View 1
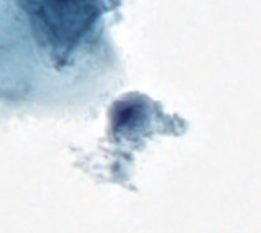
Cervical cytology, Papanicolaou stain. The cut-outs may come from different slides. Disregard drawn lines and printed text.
{"finding": "Trichomonas vaginalis", "category": "organism"}
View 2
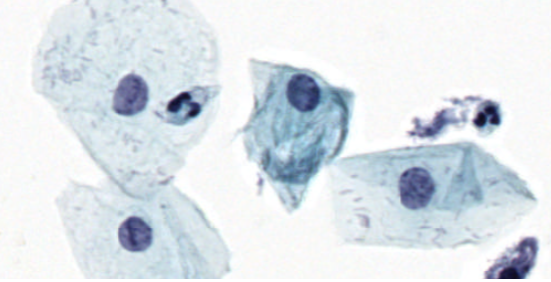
{"finding": "intermediate squamous cell(s)", "category": "normal cellular component"}
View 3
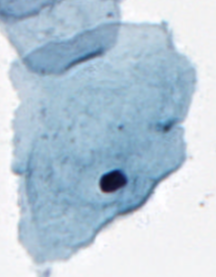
{"finding": "superficial squamous cell(s)", "category": "normal cellular component"}